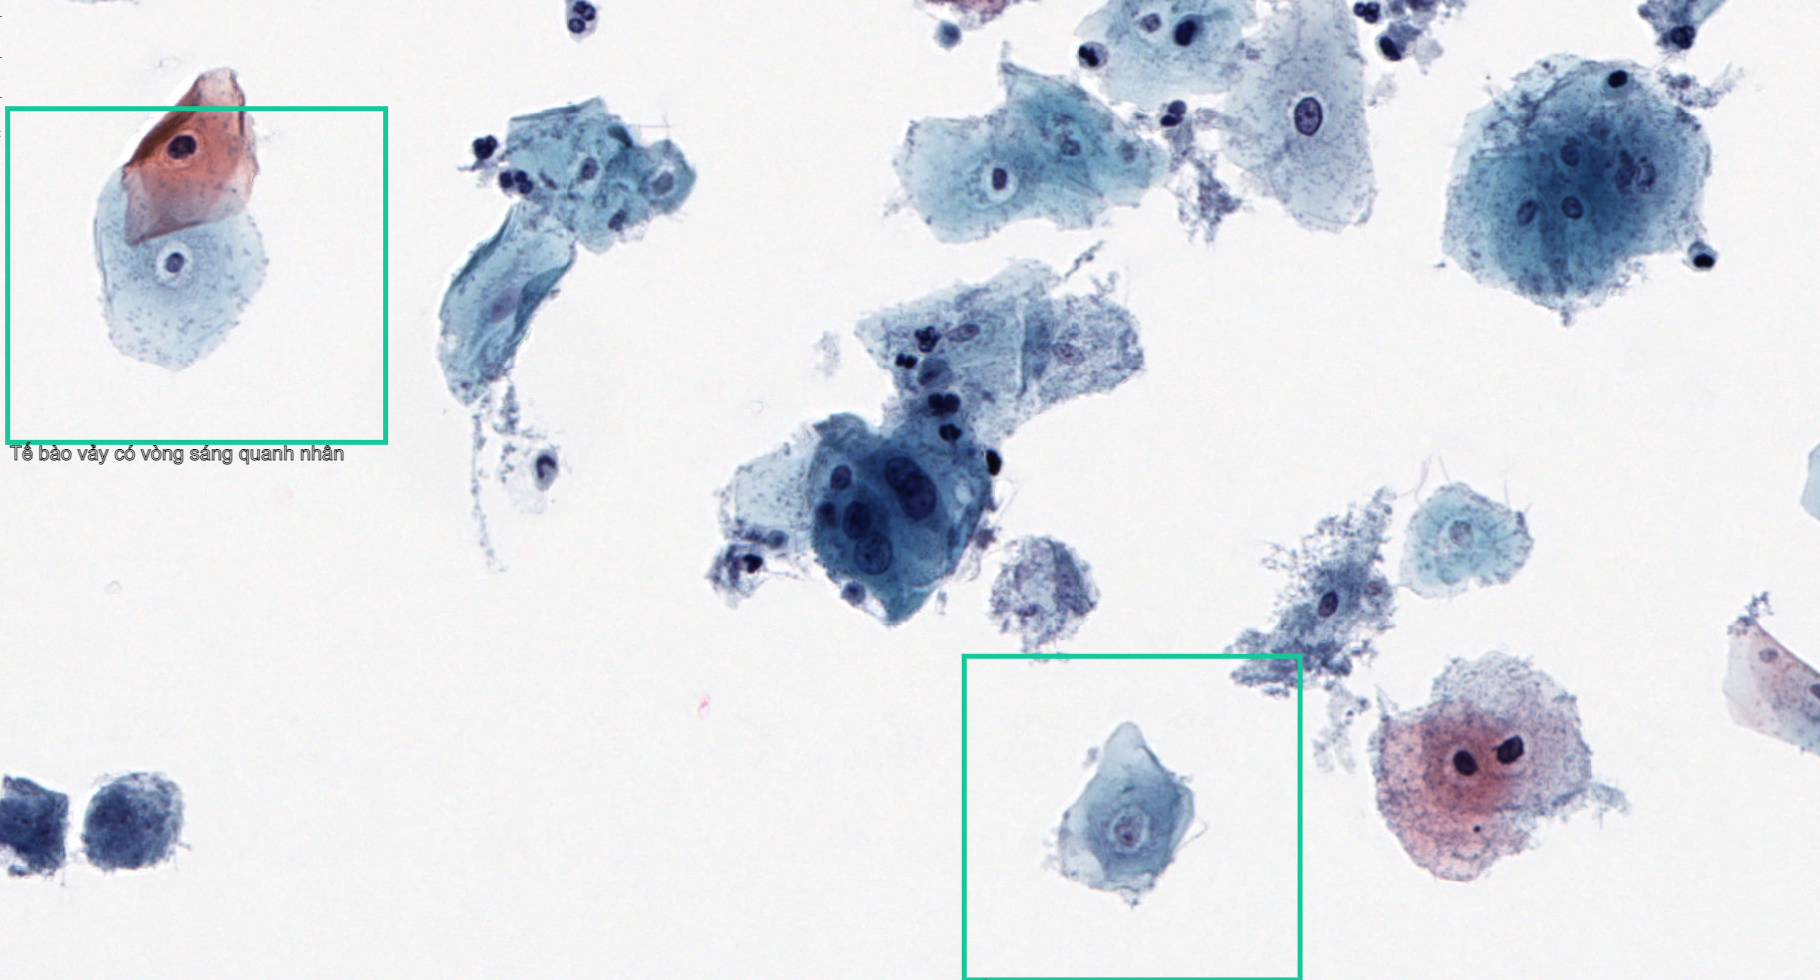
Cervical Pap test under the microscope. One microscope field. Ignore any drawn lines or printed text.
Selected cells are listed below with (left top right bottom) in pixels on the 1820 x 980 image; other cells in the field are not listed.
1. Squamous cell(s) with a perinuclear halo: (866 49 1142 308)
2. Squamous cell(s) with a perinuclear halo: (964 656 1300 980)